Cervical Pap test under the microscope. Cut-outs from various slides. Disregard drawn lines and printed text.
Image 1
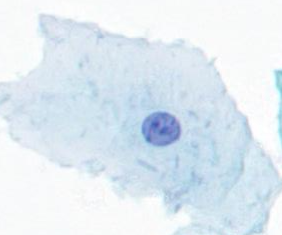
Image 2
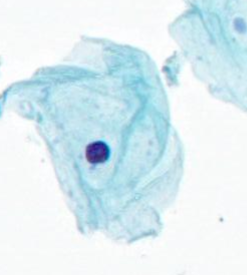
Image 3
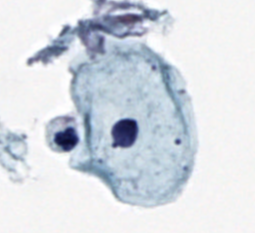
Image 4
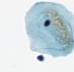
Image 1: intermediate squamous cell(s)
Image 2: atypical squamous cells of undetermined significance (ASC-US)
Image 3: superficial squamous cell(s)
Image 4: superficial squamous cell(s)